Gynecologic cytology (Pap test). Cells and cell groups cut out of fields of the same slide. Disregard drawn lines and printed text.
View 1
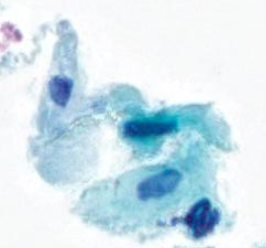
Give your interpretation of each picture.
Squamous metaplasia.
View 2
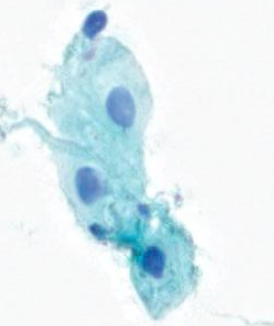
Squamous metaplasia.
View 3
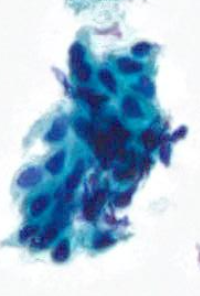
Read as squamous metaplasia.
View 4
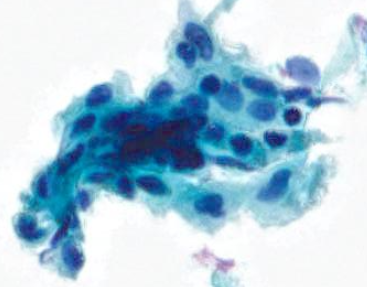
This shows squamous metaplasia.
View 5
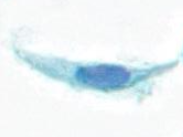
Seen here: squamous metaplasia (category: non-neoplastic finding).
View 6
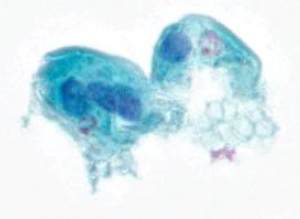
This shows squamous metaplasia.